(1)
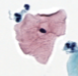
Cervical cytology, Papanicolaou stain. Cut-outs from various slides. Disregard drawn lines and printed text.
The finding here is superficial squamous cell(s).
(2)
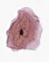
Read as superficial squamous cell(s).
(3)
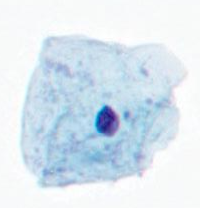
Intermediate squamous cell(s). Category: normal cellular component.
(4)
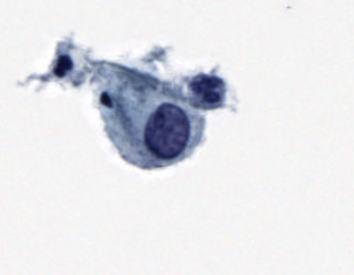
Squamous metaplasia. Category: non-neoplastic finding.